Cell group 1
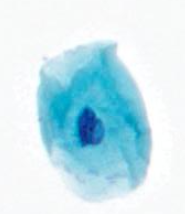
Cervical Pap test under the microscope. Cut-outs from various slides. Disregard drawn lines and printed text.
Superficial squamous cell(s).
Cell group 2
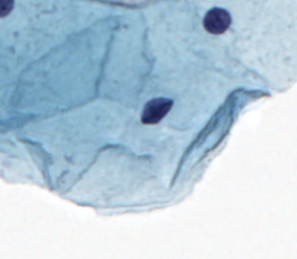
Read as intermediate squamous cell(s).
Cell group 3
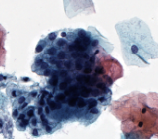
Seen here: endocervical glandular cell(s) (category: normal cellular component).